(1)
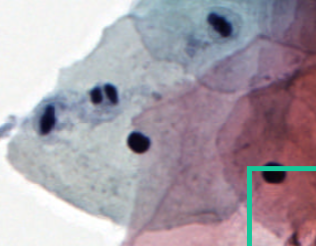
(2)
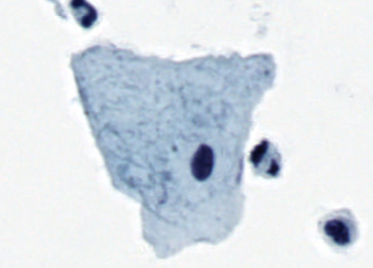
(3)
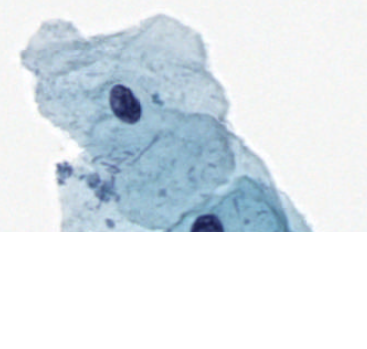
Cervical cytology, Papanicolaou stain.
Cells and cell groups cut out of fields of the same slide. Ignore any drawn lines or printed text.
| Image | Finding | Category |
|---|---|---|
| 1 | superficial squamous cell(s) | normal cellular component |
| 2 | superficial squamous cell(s) | normal cellular component |
| 3 | intermediate squamous cell(s) | normal cellular component |